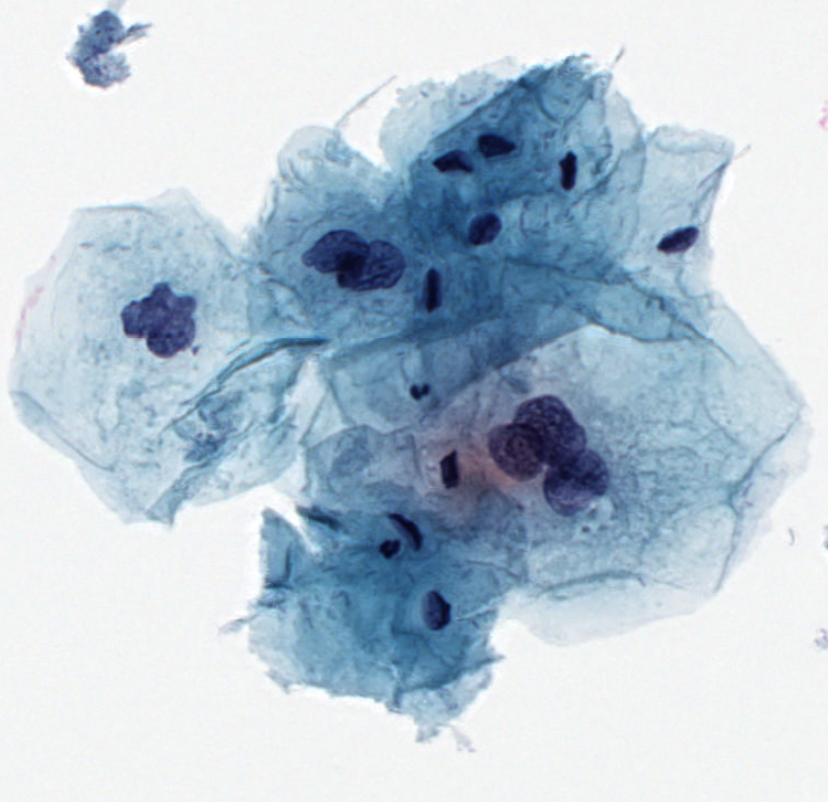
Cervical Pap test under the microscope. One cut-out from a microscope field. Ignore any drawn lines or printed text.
Seen here: LSIL (category: epithelial cell abnormality, squamous).